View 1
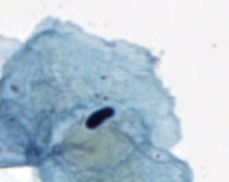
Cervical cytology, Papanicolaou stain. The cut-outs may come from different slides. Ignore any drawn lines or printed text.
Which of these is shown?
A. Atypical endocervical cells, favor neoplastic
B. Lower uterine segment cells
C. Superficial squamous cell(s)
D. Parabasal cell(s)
C. Superficial squamous cell(s)
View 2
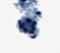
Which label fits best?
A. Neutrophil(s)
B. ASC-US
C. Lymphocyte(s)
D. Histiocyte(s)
A. Neutrophil(s)
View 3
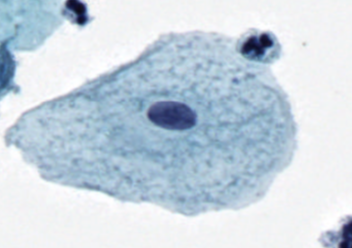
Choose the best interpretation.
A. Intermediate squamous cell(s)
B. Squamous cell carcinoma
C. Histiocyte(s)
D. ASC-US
A. Intermediate squamous cell(s)